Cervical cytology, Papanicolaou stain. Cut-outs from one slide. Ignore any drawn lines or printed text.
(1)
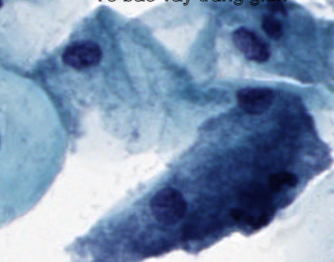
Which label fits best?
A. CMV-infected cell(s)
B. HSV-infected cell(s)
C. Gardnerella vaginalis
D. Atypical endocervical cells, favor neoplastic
C. Gardnerella vaginalis
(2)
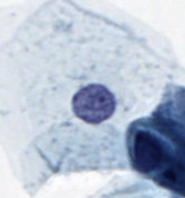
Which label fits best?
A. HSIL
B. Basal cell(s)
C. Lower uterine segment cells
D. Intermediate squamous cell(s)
D. Intermediate squamous cell(s)
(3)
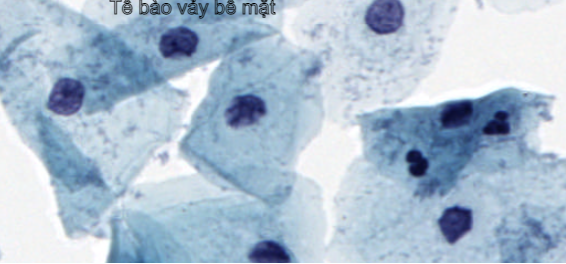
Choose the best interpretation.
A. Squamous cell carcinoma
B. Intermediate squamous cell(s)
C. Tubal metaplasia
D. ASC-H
B. Intermediate squamous cell(s)